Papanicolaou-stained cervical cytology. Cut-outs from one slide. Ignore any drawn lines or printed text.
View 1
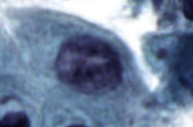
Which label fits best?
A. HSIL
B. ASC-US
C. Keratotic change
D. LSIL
D. LSIL
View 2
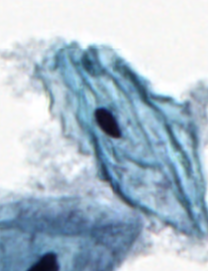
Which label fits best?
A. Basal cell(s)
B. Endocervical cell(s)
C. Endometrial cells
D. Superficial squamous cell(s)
D. Superficial squamous cell(s)
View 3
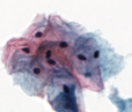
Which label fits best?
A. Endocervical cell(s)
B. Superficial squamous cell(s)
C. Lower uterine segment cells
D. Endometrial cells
B. Superficial squamous cell(s)